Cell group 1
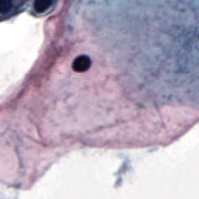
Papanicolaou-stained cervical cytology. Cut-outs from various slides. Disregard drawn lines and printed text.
Finding: superficial squamous cell(s)
Category: normal cellular component
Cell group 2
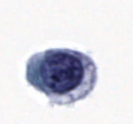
Finding: ASC-H
Category: epithelial cell abnormality, squamous
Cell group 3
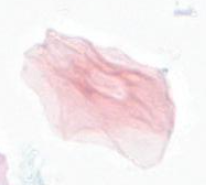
Finding: superficial squamous cell(s)
Category: normal cellular component
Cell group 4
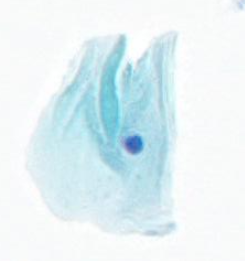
Finding: intermediate squamous cell(s)
Category: normal cellular component